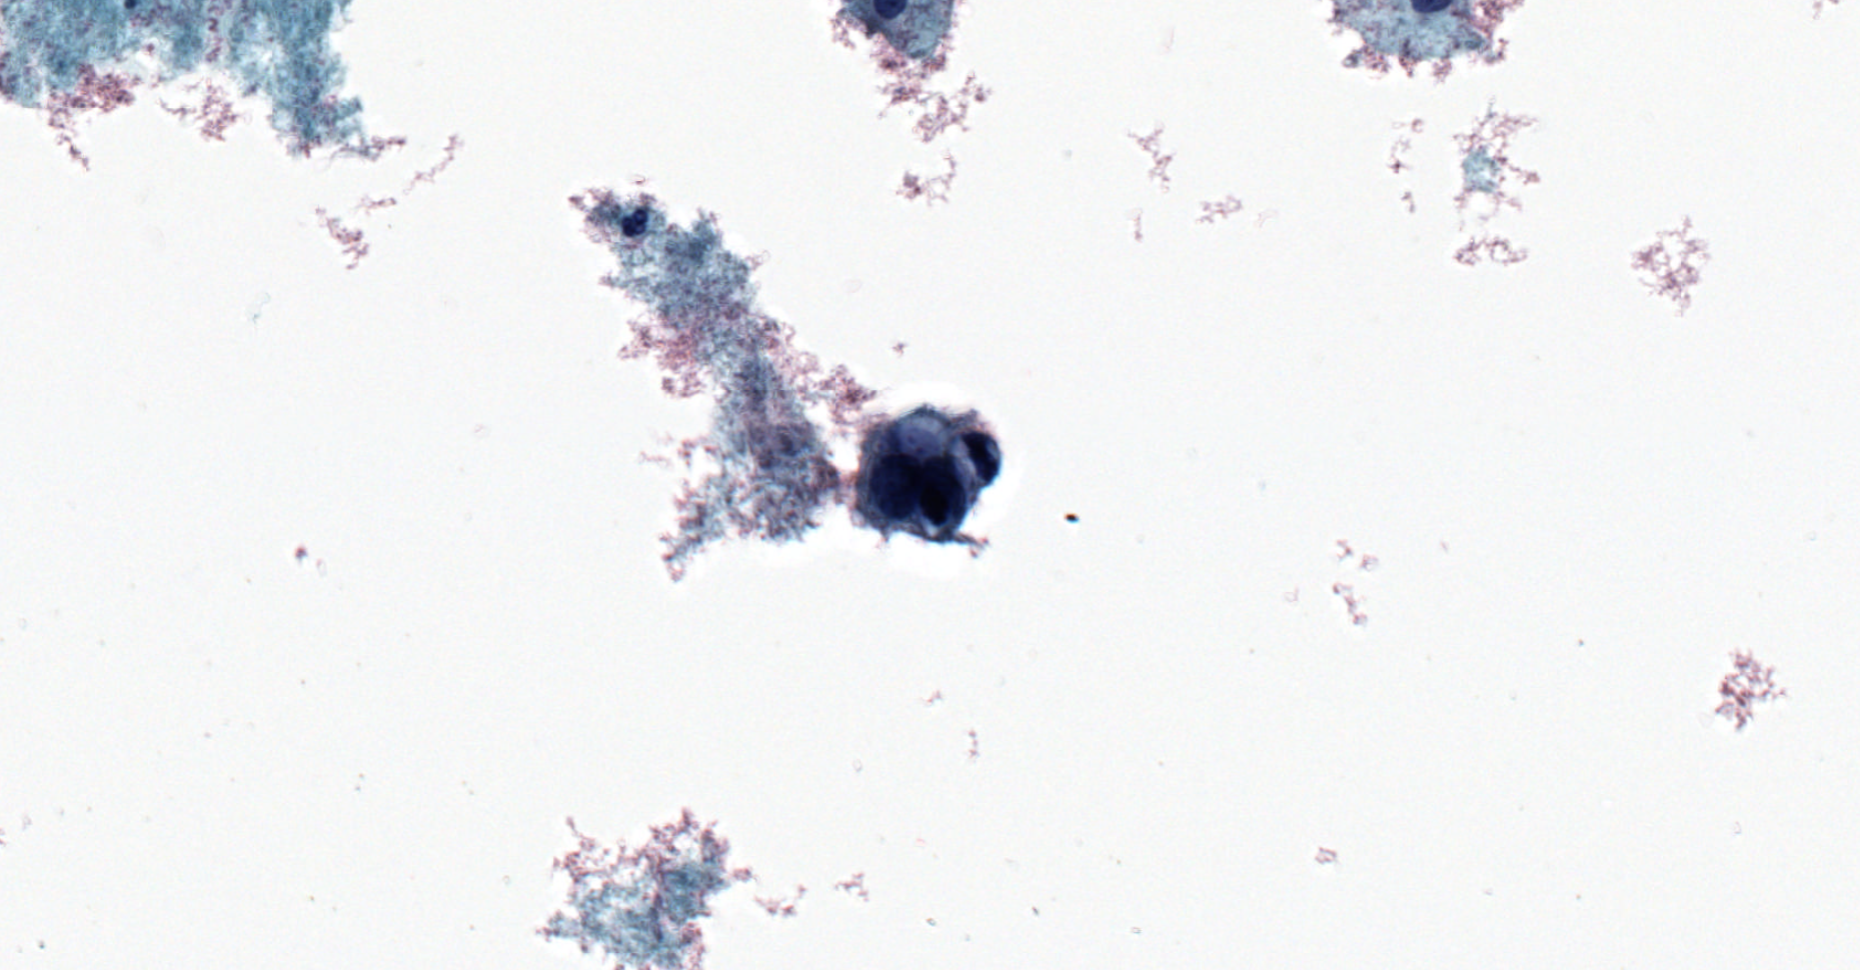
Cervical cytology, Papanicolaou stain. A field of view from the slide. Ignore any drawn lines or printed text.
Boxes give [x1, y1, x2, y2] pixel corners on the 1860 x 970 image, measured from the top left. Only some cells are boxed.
Endocervical adenocarcinoma at [789, 309, 1122, 555]